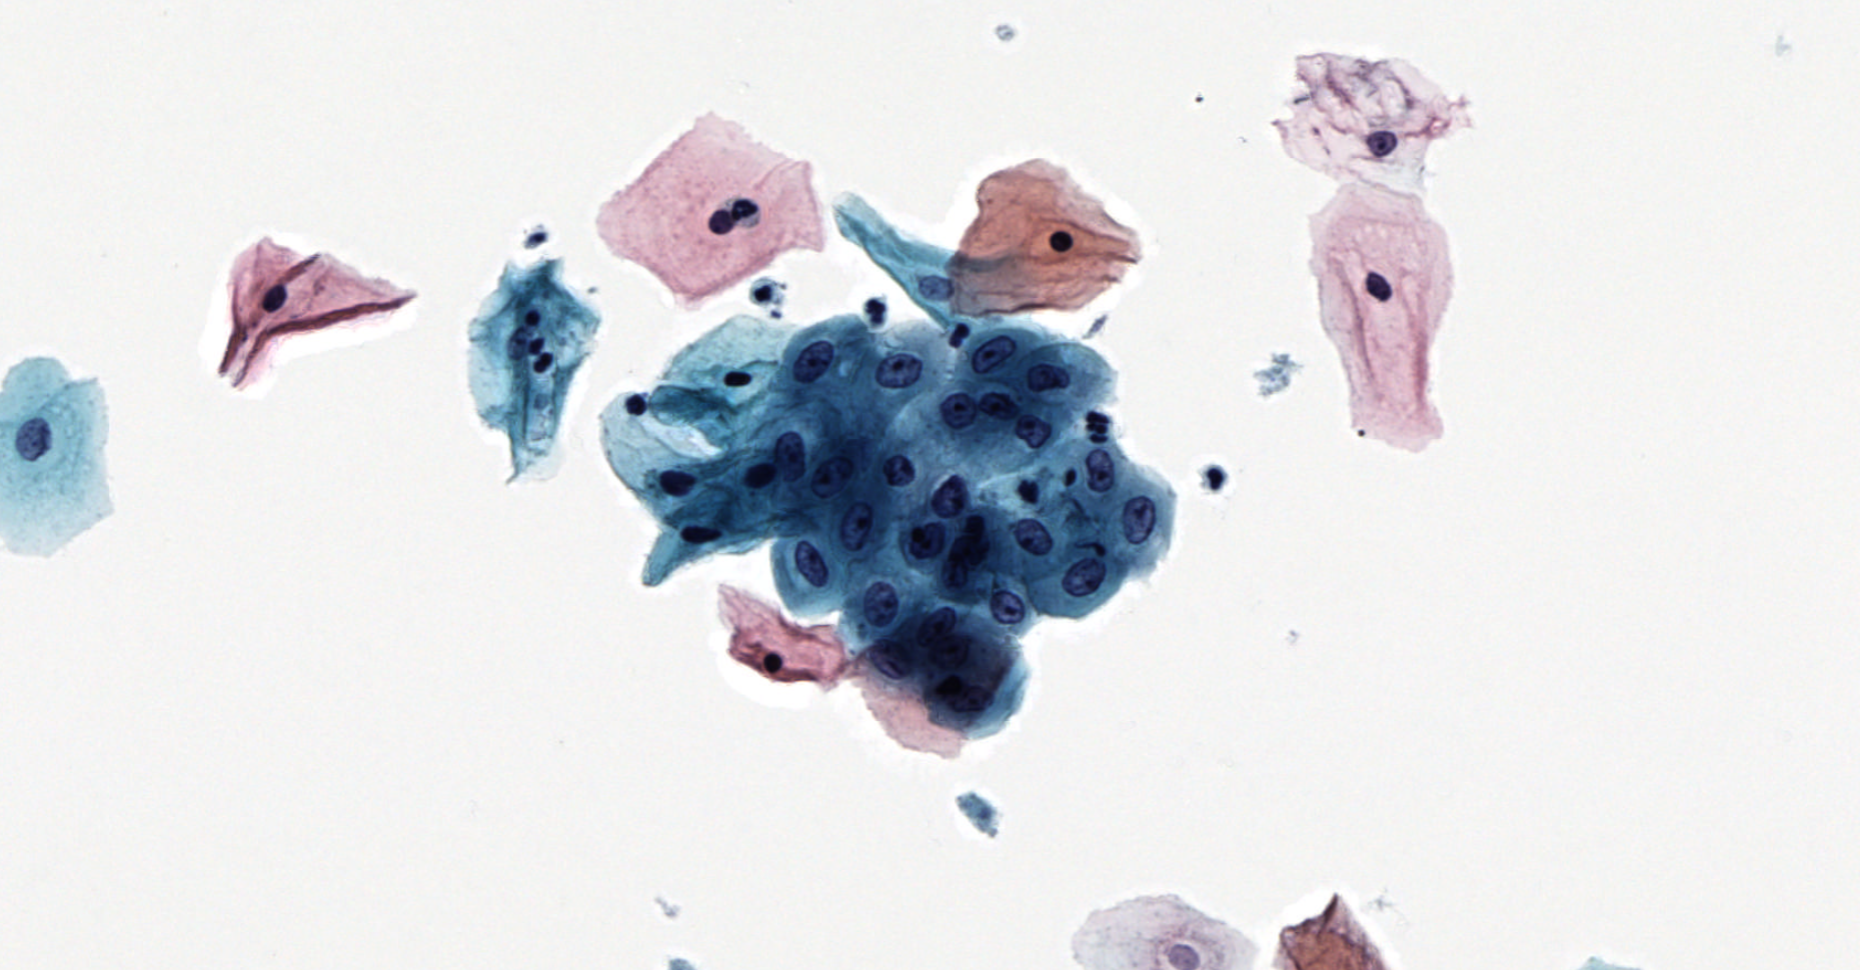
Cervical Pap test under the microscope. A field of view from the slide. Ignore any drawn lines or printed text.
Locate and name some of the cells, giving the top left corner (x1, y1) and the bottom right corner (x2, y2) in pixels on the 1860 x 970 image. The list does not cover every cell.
- x1=190, y1=203, x2=432, y2=448: superficial squamous cell(s)
- x1=439, y1=253, x2=604, y2=493: superficial squamous cell(s)
- x1=593, y1=99, x2=830, y2=296: superficial squamous cell(s)
- x1=941, y1=142, x2=1133, y2=301: superficial squamous cell(s)
- x1=1265, y1=178, x2=1563, y2=477: superficial squamous cell(s)
- x1=1278, y1=54, x2=1475, y2=174: superficial squamous cell(s)